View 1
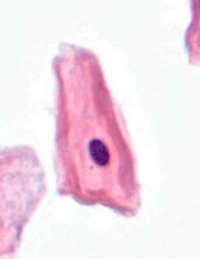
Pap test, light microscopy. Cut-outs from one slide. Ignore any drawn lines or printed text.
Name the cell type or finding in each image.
Interpretation: superficial squamous cell(s).
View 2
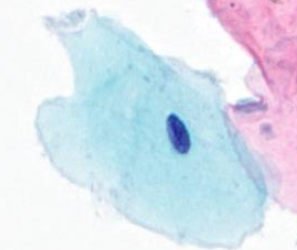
This shows superficial squamous cell(s).
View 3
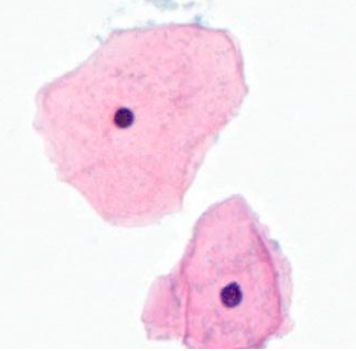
Superficial squamous cell(s). Category: normal cellular component.
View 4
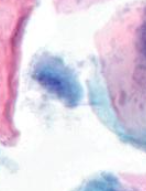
Seen here: Trichomonas vaginalis (category: organism).